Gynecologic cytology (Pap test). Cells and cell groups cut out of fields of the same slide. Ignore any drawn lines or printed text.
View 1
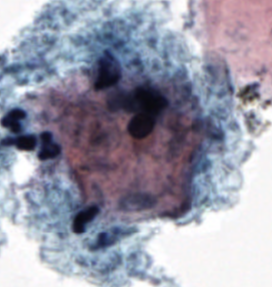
Finding: superficial squamous cell(s)
Category: normal cellular component
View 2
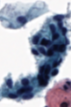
Finding: endocervical cell(s)
Category: normal cellular component
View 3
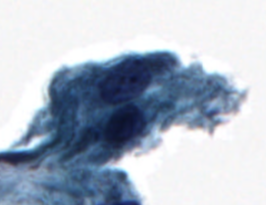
Finding: endocervical cell(s)
Category: normal cellular component
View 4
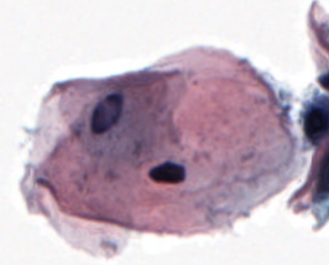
Finding: superficial squamous cell(s)
Category: normal cellular component
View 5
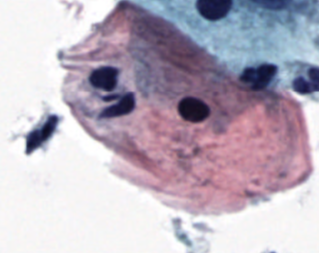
Finding: superficial squamous cell(s)
Category: normal cellular component